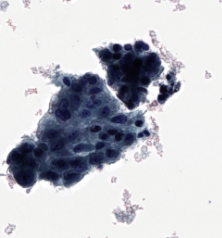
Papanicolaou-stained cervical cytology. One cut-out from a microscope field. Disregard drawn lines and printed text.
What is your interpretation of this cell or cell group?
Seen here: HSIL (category: epithelial cell abnormality, squamous).